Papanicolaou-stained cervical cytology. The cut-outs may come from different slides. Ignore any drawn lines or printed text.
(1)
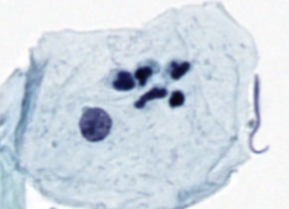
Read as intermediate squamous cell(s).
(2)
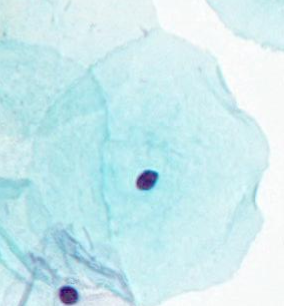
Read as superficial squamous cell(s).
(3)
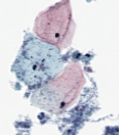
This shows superficial squamous cell(s).
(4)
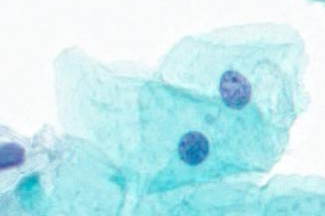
Interpretation: intermediate squamous cell(s).
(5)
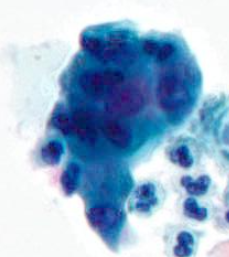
Read as squamous metaplasia.